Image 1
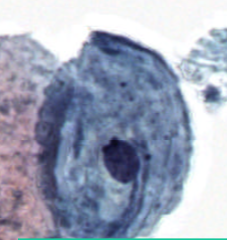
Cervical Pap test under the microscope.
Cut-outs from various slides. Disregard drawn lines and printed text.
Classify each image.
The finding here is intermediate squamous cell(s).
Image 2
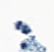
Interpretation: polymorphonuclear neutrophil(s).
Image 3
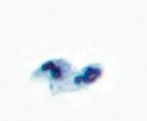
Polymorphonuclear neutrophil(s).
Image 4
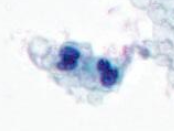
Polymorphonuclear neutrophil(s).
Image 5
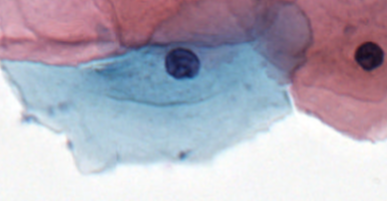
Interpretation: intermediate squamous cell(s).
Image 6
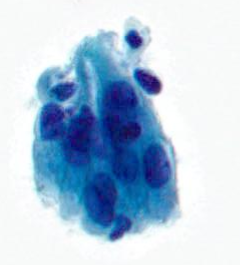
Atypical glandular cells, favor neoplastic (AGC-FN).
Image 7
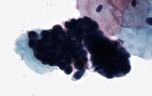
Interpretation: endocervical glandular cell(s).
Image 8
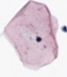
Superficial squamous cell(s).